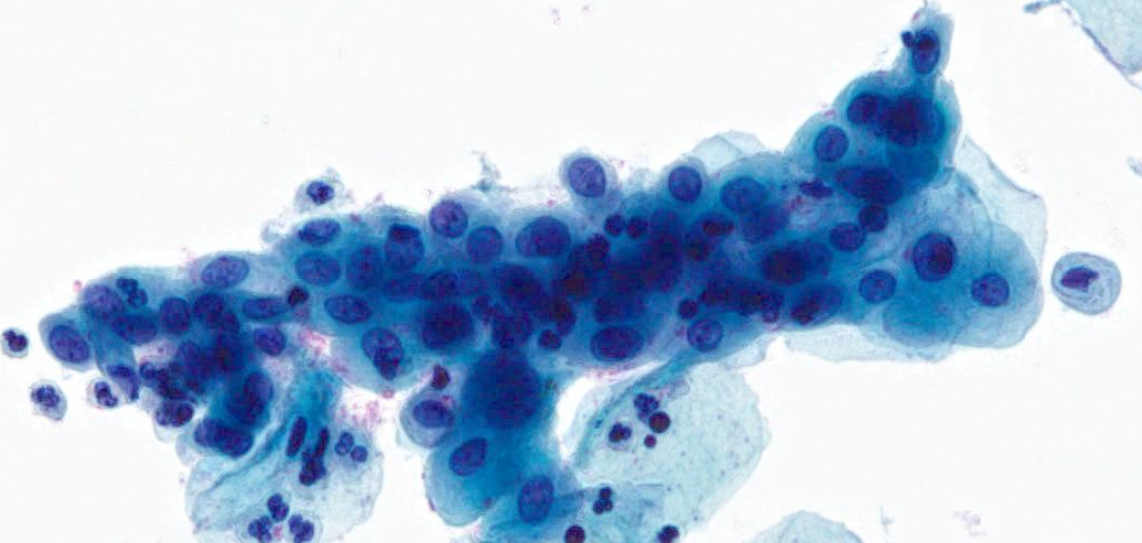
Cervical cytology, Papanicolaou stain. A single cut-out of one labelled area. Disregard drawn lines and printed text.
Squamous metaplasia.